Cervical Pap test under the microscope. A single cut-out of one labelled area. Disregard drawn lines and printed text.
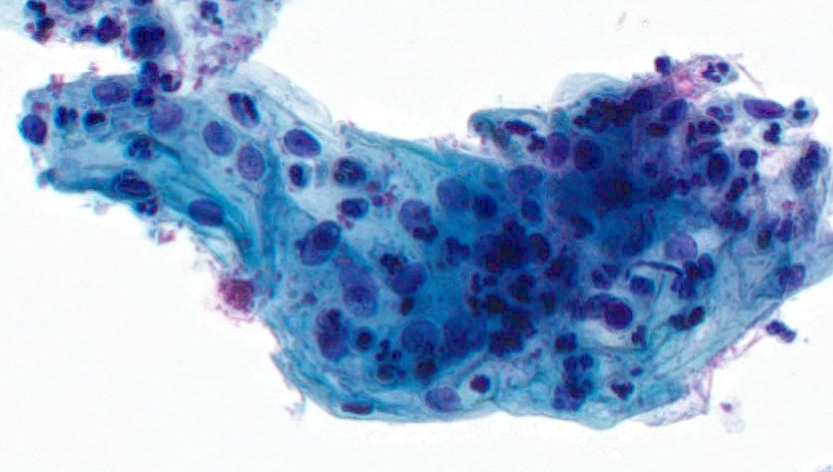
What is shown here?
This shows HSIL.